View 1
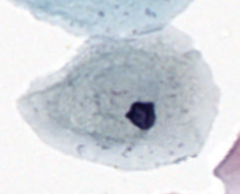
Gynecologic cytology (Pap test).
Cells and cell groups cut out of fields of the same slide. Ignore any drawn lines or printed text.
Superficial squamous cell(s).
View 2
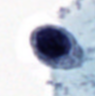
HSIL. Category: epithelial cell abnormality, squamous.
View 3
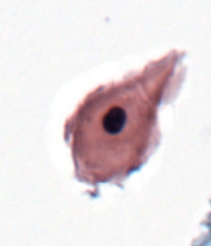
This shows superficial squamous cell(s).
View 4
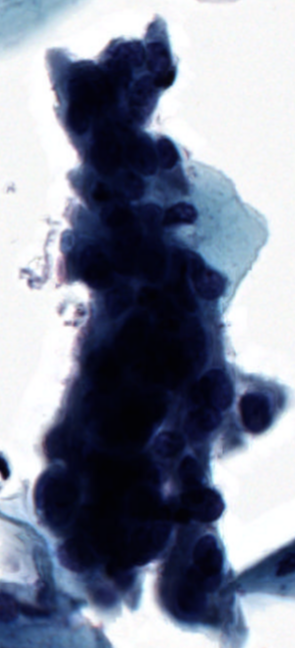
Seen here: endocervical cell(s) (category: normal cellular component).
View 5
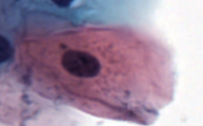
Interpretation: ASC-US.